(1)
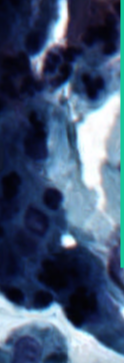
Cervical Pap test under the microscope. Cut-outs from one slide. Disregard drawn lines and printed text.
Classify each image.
Seen here: endocervical cell(s) (category: normal cellular component).
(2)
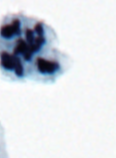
This shows neutrophil(s).
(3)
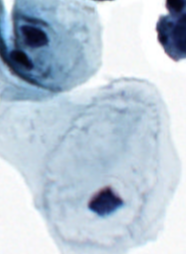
Interpretation: superficial squamous cell(s).
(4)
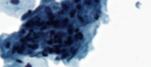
Neutrophil(s).
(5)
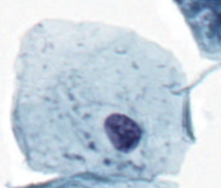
Interpretation: intermediate squamous cell(s).
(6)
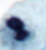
Neutrophil(s).